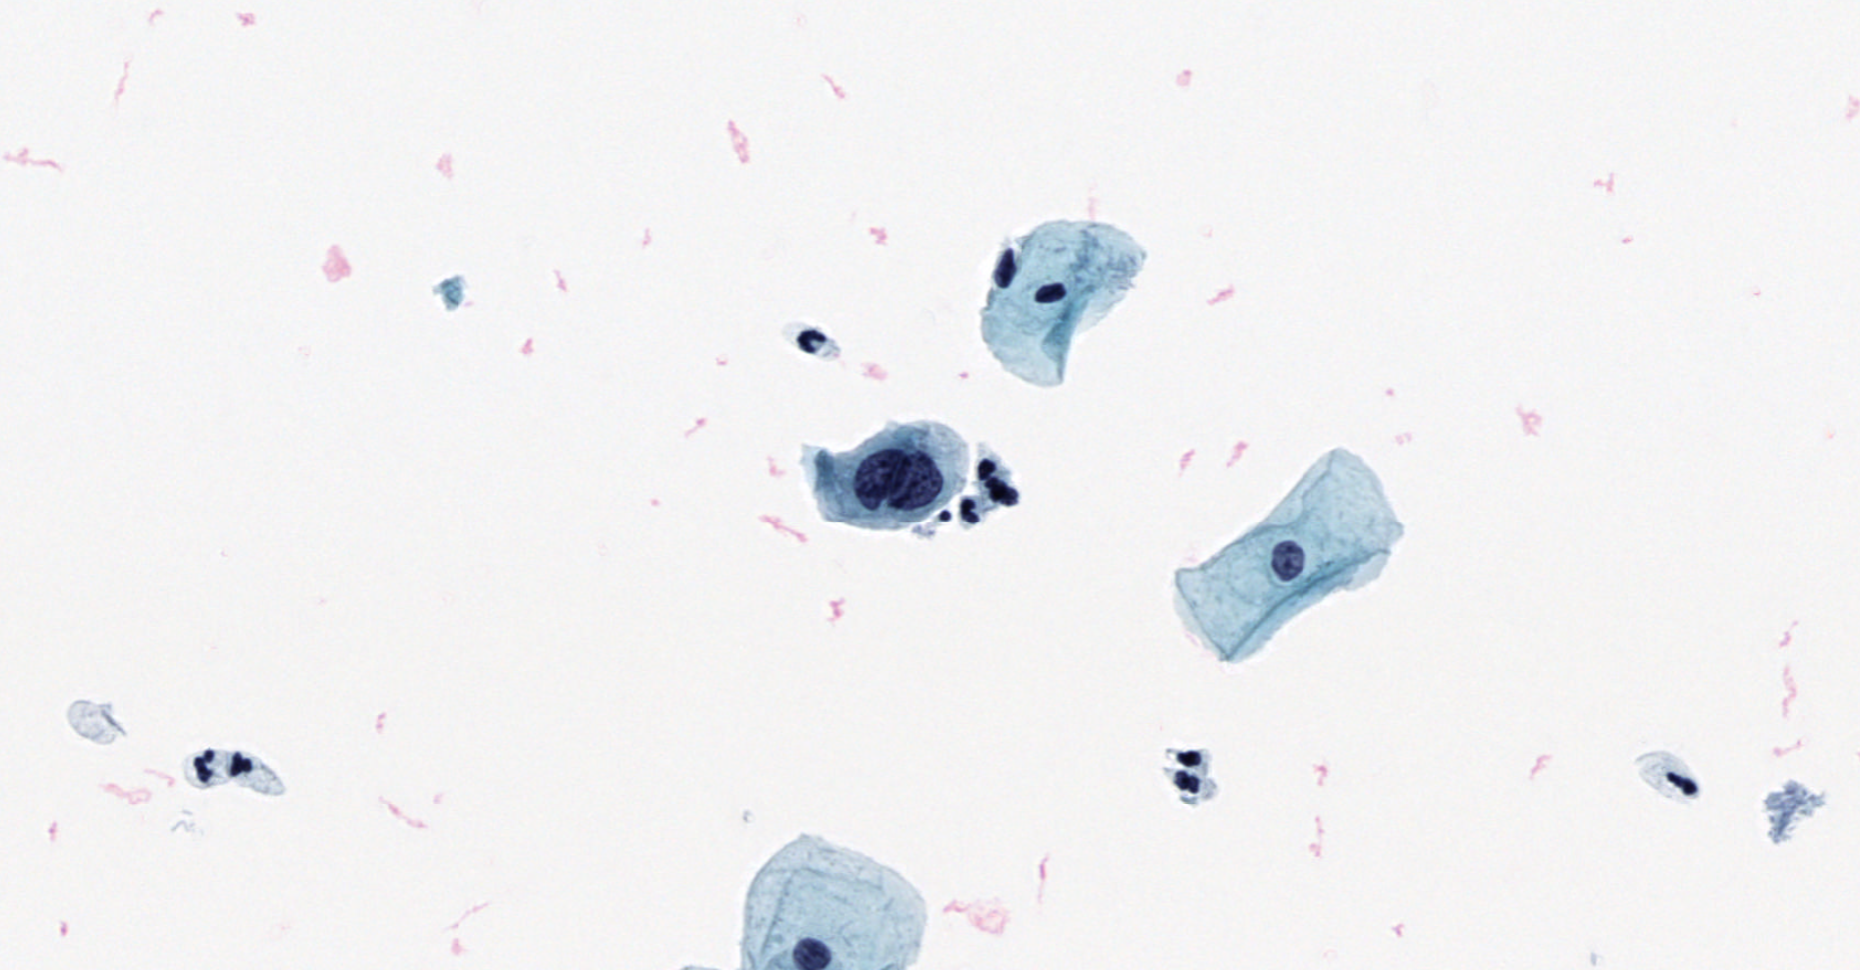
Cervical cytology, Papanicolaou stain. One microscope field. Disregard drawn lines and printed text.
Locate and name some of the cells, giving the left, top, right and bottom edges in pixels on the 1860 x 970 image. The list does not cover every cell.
ASC-H at left=721, top=355, right=1069, bottom=584
Intermediate squamous cell(s) at left=1160, top=431, right=1453, bottom=737